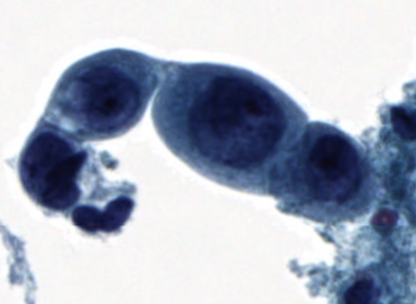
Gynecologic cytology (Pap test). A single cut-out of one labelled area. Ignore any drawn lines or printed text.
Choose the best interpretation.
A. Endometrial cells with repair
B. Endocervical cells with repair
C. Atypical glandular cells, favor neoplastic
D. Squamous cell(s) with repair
C. Atypical glandular cells, favor neoplastic